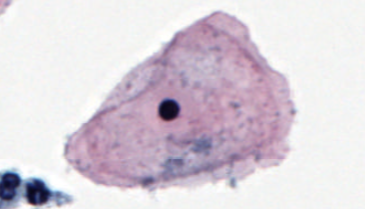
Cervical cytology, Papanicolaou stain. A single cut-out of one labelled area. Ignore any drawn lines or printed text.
This shows superficial squamous cell(s).